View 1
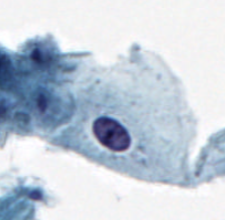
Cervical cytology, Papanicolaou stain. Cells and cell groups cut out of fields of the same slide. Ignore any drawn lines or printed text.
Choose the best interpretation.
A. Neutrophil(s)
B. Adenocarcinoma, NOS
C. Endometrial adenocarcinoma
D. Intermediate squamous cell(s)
D. Intermediate squamous cell(s)
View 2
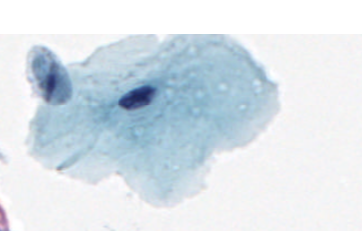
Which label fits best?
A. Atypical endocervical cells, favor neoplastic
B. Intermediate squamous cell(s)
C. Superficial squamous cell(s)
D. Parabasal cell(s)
C. Superficial squamous cell(s)